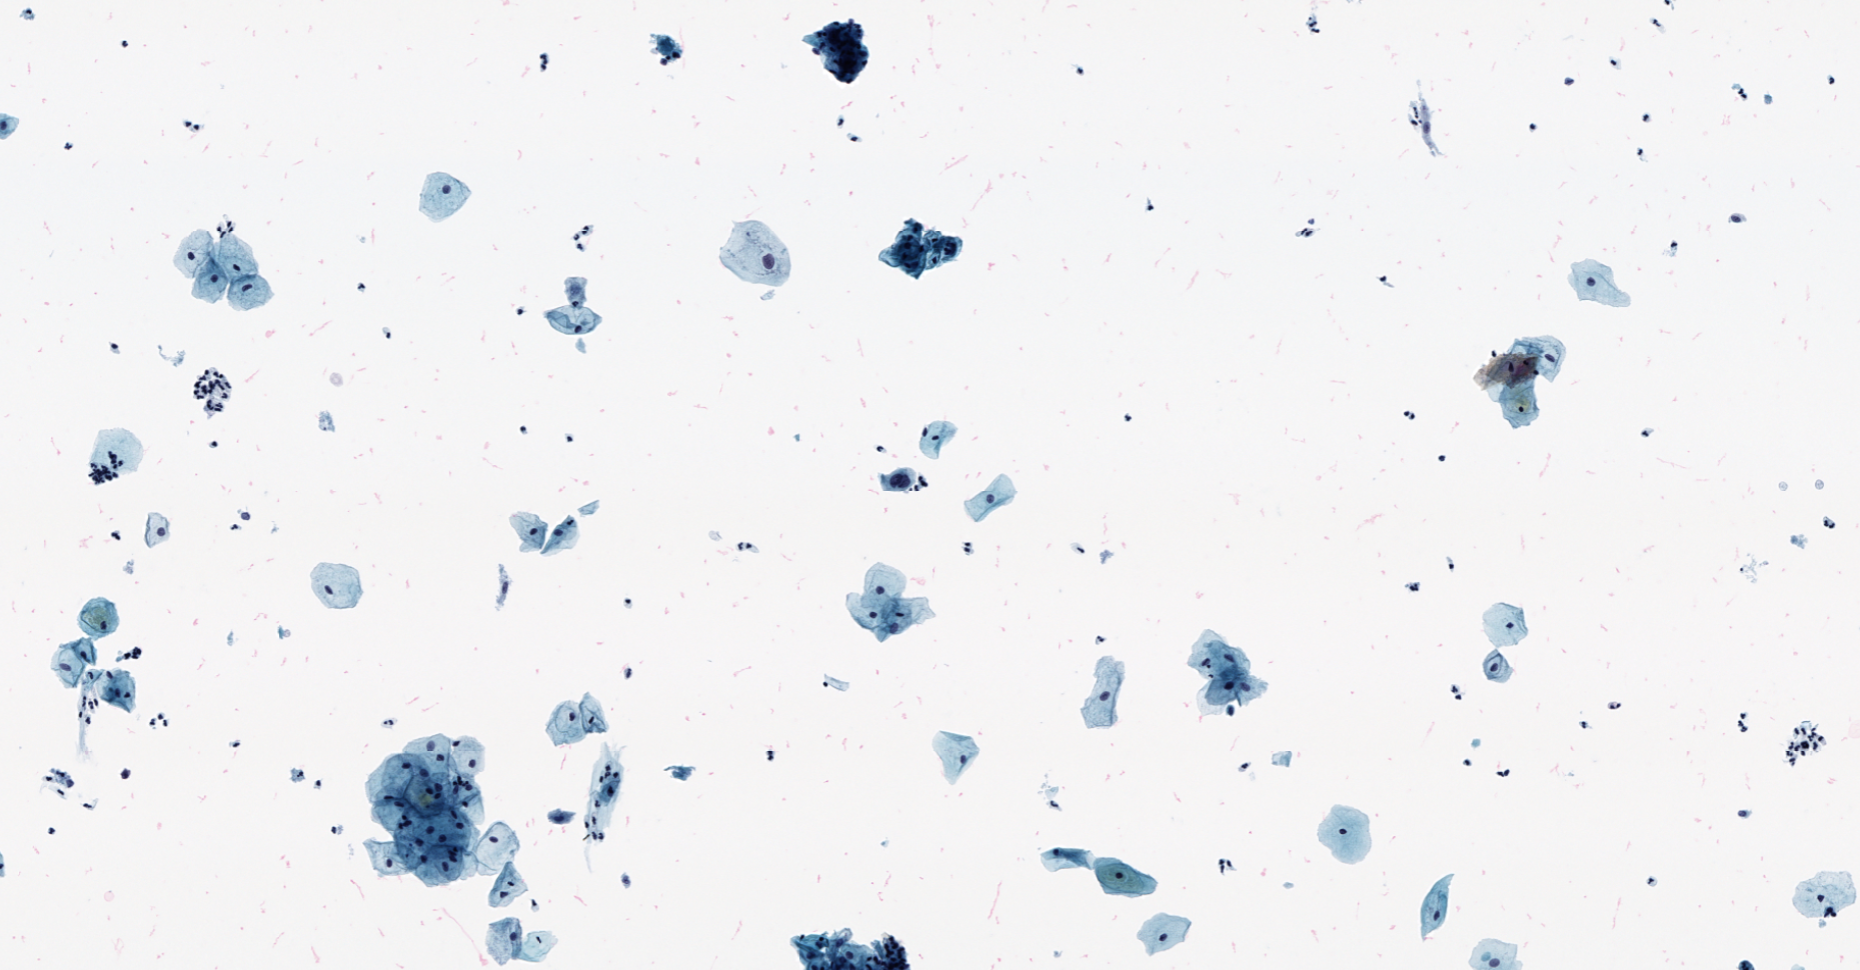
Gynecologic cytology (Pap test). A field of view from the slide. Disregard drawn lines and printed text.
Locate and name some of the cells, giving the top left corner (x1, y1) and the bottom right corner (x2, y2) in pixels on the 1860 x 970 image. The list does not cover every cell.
- x1=852, y1=442, x2=944, y2=530: atypical squamous cells, cannot exclude HSIL (ASC-H)